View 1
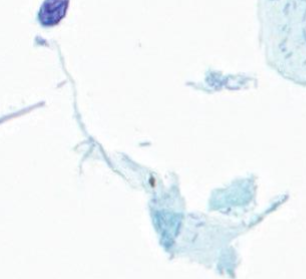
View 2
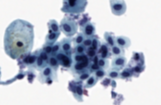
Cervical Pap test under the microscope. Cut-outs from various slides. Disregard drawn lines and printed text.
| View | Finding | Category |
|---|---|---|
| 1 | fungal organisms morphologically consistent with Candida spp. | organism |
| 2 | ASC-H | epithelial cell abnormality, squamous |